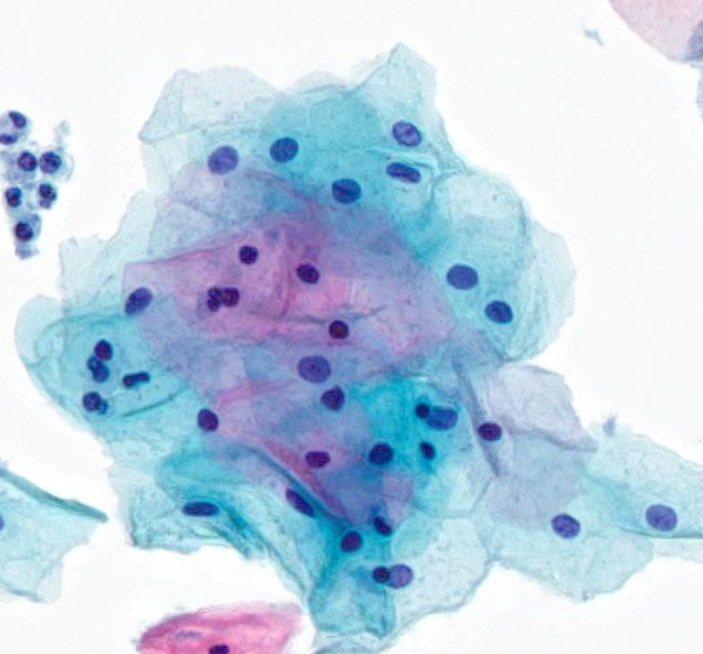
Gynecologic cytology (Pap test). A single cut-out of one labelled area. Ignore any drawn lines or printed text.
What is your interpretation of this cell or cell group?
Seen here: intermediate squamous cell(s) (category: normal cellular component).